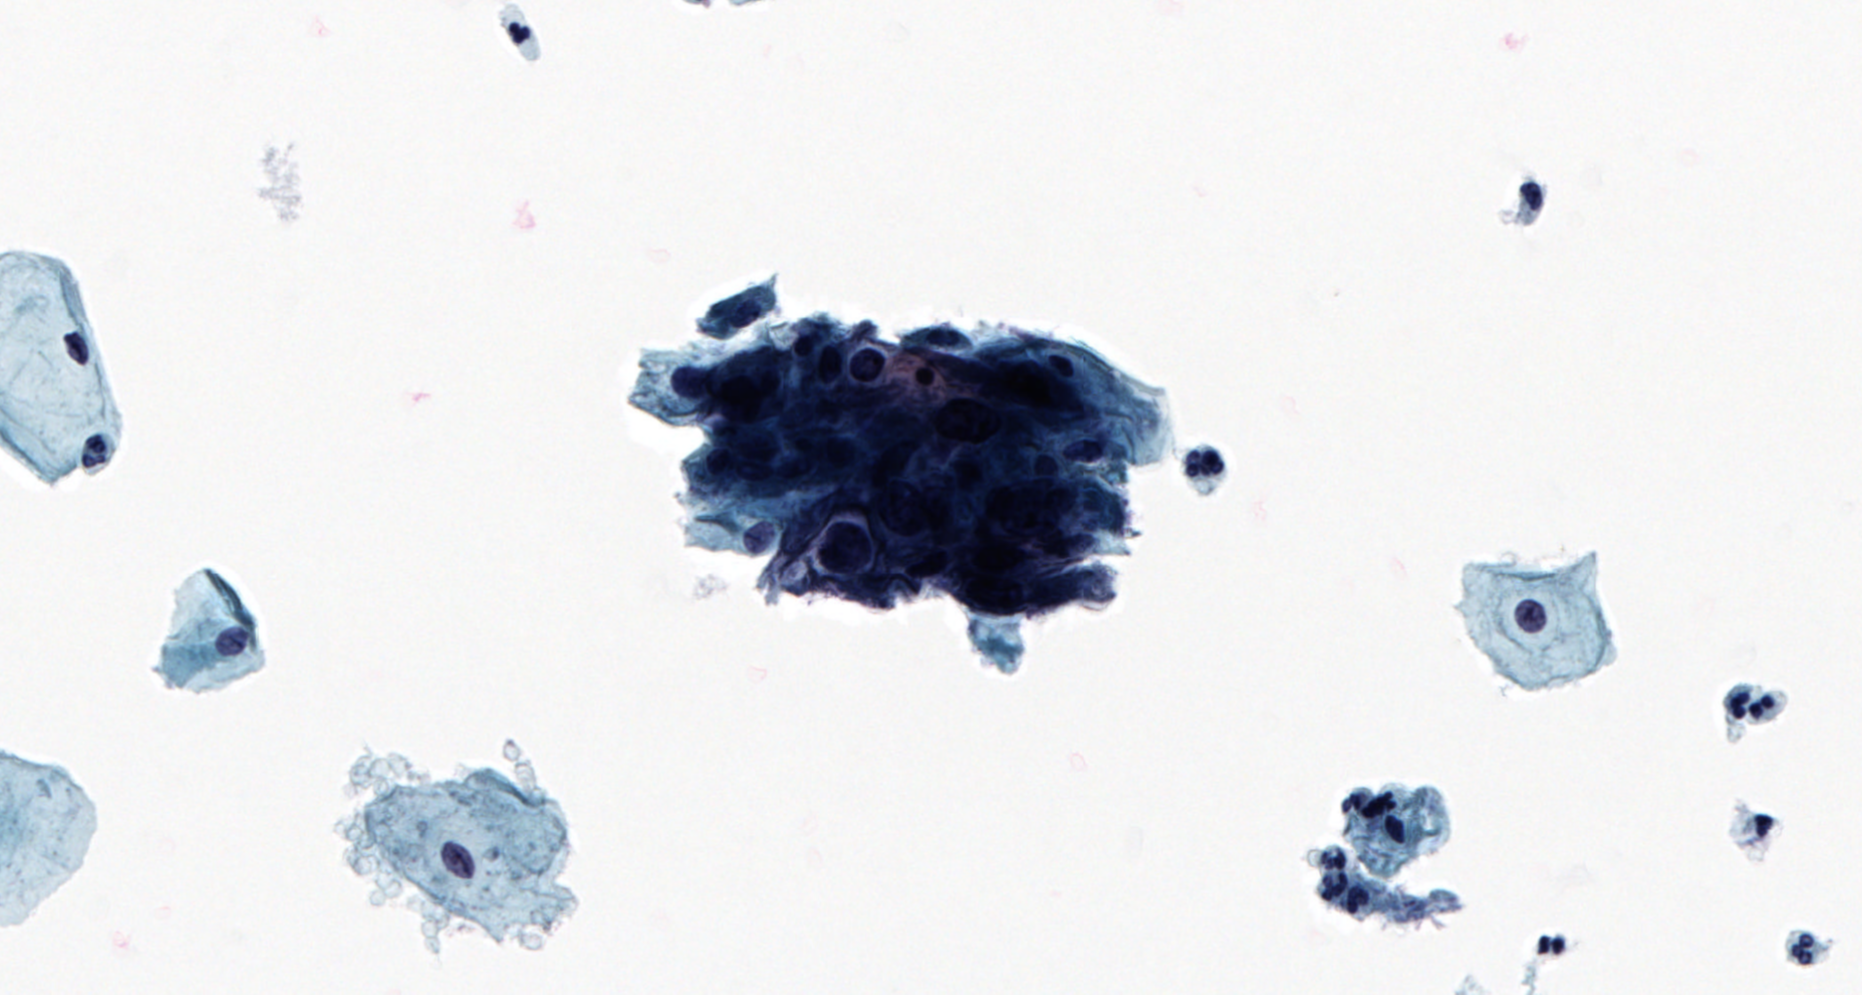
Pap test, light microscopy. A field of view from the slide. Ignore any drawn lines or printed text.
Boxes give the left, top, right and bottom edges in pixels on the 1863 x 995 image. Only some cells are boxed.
- left=0, top=205, right=129, bottom=493: intermediate squamous cell(s)
- left=117, top=545, right=299, bottom=714: intermediate squamous cell(s)
- left=307, top=718, right=643, bottom=962: intermediate squamous cell(s)
- left=606, top=218, right=1331, bottom=818: low-grade squamous intraepithelial lesion (LSIL)
- left=1167, top=430, right=1260, bottom=506: polymorphonuclear neutrophil(s)
- left=1283, top=751, right=1508, bottom=948: polymorphonuclear neutrophil(s)
- left=1399, top=387, right=1786, bottom=908: intermediate squamous cell(s)
- left=1436, top=517, right=1661, bottom=707: intermediate squamous cell(s)
- left=1708, top=652, right=1803, bottom=756: polymorphonuclear neutrophil(s)
- left=1774, top=899, right=1845, bottom=983: polymorphonuclear neutrophil(s)